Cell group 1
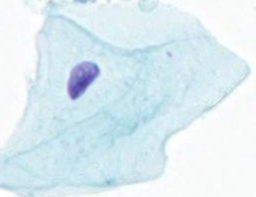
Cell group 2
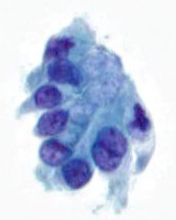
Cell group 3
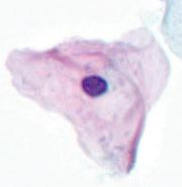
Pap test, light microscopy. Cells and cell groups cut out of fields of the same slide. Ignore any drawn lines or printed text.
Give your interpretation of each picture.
Cell group 1: intermediate squamous cell(s)
Cell group 2: endocervical glandular cell(s)
Cell group 3: superficial squamous cell(s)